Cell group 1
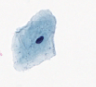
Pap test, light microscopy.
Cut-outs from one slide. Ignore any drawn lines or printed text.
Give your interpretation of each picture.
Interpretation: superficial squamous cell(s).
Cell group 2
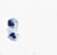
Read as neutrophil(s).
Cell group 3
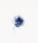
Read as neutrophil(s).
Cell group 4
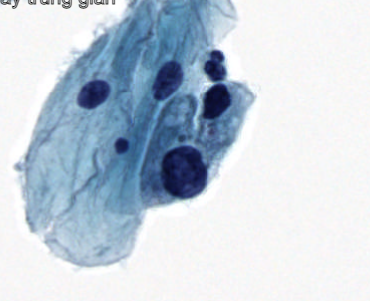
The finding here is atypical squamous cells of undetermined significance (ASC-US).
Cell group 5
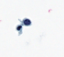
Interpretation: neutrophil(s).